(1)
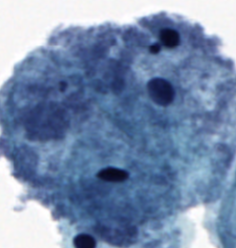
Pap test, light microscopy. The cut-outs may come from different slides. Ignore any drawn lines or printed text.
Finding: Gardnerella vaginalis (shift in flora suggestive of bacterial vaginosis)
Category: organism
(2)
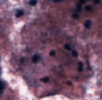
Finding: Gardnerella vaginalis (shift in flora suggestive of bacterial vaginosis)
Category: organism
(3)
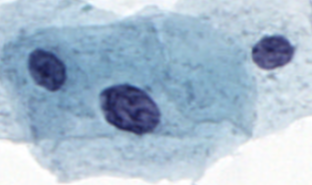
Finding: atypical squamous cells of undetermined significance (ASC-US)
Category: epithelial cell abnormality, squamous
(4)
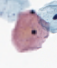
Finding: superficial squamous cell(s)
Category: normal cellular component
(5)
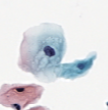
Finding: intermediate squamous cell(s)
Category: normal cellular component
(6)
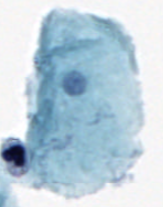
Finding: intermediate squamous cell(s)
Category: normal cellular component
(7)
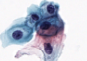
Finding: low-grade squamous intraepithelial lesion (LSIL)
Category: epithelial cell abnormality, squamous
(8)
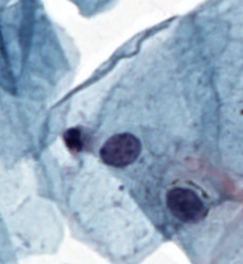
Finding: intermediate squamous cell(s)
Category: normal cellular component